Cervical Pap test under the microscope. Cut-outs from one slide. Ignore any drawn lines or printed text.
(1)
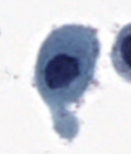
Squamous metaplasia.
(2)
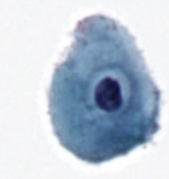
Read as squamous metaplasia.
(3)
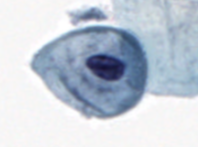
Squamous metaplasia. Category: non-neoplastic finding.